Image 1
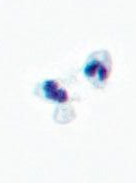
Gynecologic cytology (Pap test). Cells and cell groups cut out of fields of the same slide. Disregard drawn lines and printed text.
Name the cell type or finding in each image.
The finding here is polymorphonuclear neutrophil(s).
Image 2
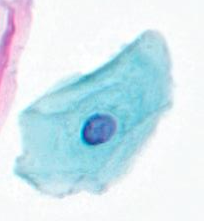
Intermediate squamous cell(s).
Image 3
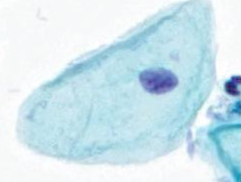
Read as intermediate squamous cell(s).
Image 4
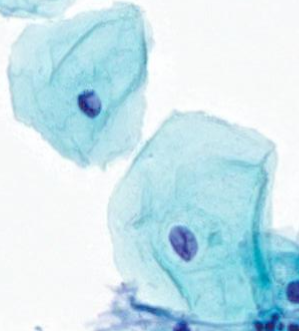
Interpretation: intermediate squamous cell(s).
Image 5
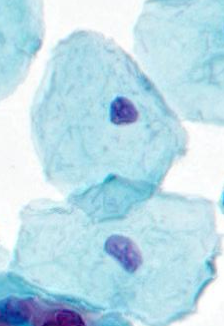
This shows intermediate squamous cell(s).